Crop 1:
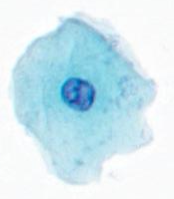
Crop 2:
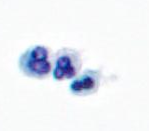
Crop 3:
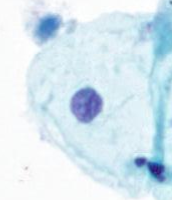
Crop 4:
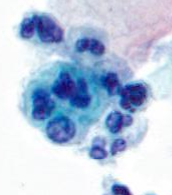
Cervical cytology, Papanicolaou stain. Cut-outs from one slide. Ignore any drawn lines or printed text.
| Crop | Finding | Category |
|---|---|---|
| 1 | intermediate squamous cell(s) | normal cellular component |
| 2 | polymorphonuclear neutrophil(s) | - |
| 3 | intermediate squamous cell(s) | normal cellular component |
| 4 | polymorphonuclear neutrophil(s) | - |